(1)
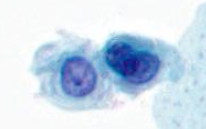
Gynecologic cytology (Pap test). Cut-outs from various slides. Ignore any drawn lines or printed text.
Interpretation: atypical squamous cells, cannot exclude HSIL (ASC-H).
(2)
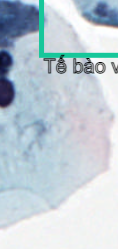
The finding here is superficial squamous cell(s).
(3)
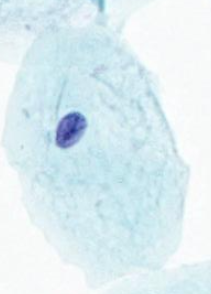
The finding here is superficial squamous cell(s).
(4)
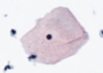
Read as superficial squamous cell(s).
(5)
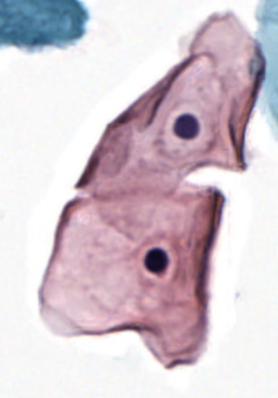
Superficial squamous cell(s).